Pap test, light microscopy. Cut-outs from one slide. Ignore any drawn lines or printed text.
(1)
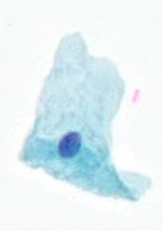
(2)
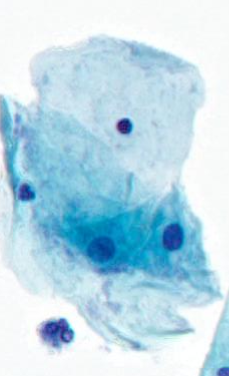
{"image_1": "intermediate squamous cell(s)", "image_2": "intermediate squamous cell(s)"}